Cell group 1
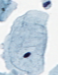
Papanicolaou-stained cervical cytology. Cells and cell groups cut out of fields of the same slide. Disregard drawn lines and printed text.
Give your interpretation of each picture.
The finding here is superficial squamous cell(s).
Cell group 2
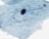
The finding here is superficial squamous cell(s).
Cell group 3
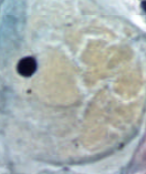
This shows superficial squamous cell(s).
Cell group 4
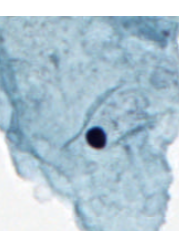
The finding here is superficial squamous cell(s).
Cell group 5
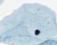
Superficial squamous cell(s).